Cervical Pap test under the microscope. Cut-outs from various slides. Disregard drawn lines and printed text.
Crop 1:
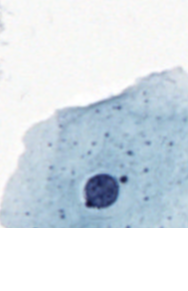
{"finding": "intermediate squamous cell(s)", "category": "normal cellular component"}
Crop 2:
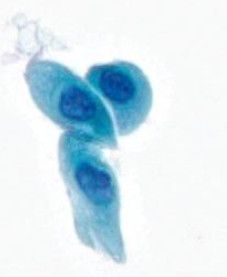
{"finding": "squamous metaplasia", "category": "non-neoplastic finding"}